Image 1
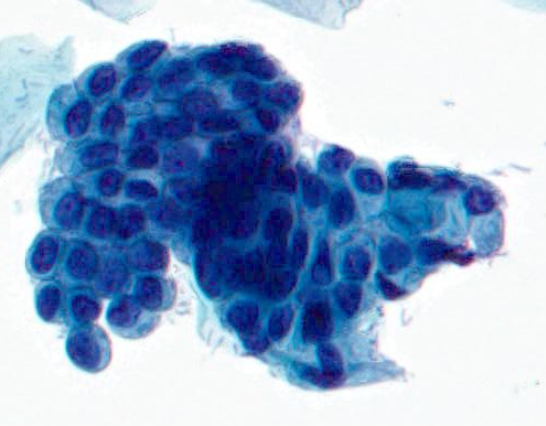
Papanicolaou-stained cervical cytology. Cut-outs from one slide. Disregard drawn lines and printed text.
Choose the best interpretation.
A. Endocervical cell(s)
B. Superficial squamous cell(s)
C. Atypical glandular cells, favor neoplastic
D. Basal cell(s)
A. Endocervical cell(s)
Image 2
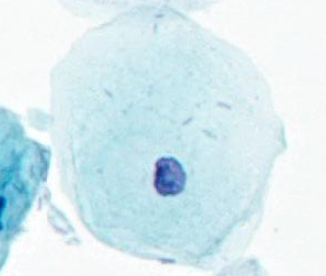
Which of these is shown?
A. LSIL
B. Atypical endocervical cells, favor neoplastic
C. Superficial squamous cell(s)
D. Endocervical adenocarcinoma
C. Superficial squamous cell(s)